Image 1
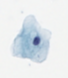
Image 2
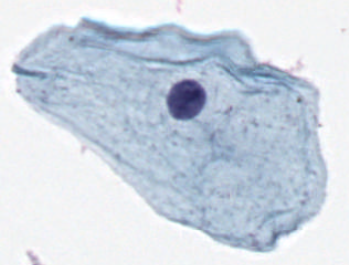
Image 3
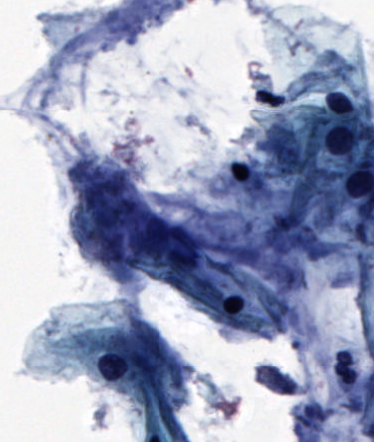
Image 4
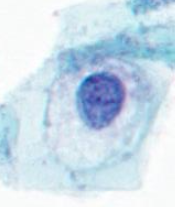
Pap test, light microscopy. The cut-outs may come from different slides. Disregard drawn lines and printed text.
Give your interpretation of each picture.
Image 1: intermediate squamous cell(s)
Image 2: intermediate squamous cell(s)
Image 3: intermediate squamous cell(s)
Image 4: low-grade squamous intraepithelial lesion (LSIL)